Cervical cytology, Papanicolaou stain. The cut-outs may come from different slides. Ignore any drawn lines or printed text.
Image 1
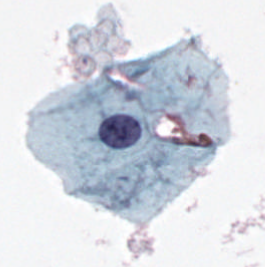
Interpretation: intermediate squamous cell(s).
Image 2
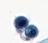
Seen here: basal cell(s) (category: normal cellular component).
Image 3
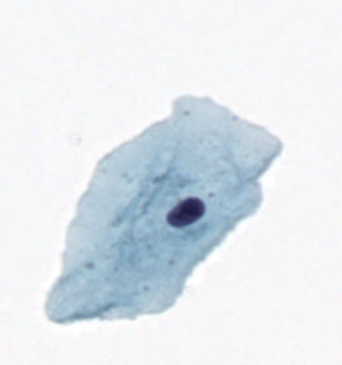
Read as superficial squamous cell(s).
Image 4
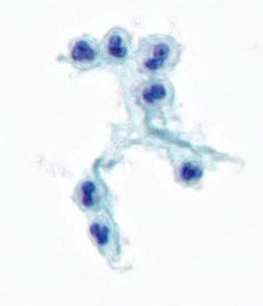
The finding here is polymorphonuclear neutrophil(s).
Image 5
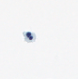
This shows polymorphonuclear neutrophil(s).
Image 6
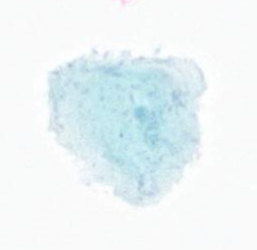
Read as superficial squamous cell(s).